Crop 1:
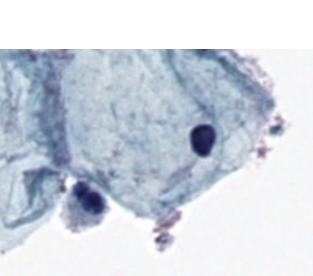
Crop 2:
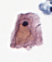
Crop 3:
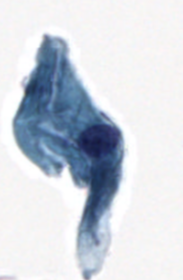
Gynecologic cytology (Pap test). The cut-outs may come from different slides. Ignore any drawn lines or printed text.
Crop 1: intermediate squamous cell(s)
Crop 2: superficial squamous cell(s)
Crop 3: intermediate squamous cell(s)